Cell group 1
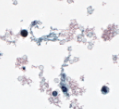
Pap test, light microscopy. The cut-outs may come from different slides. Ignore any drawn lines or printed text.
{"finding": "Candida spp.", "category": "organism"}
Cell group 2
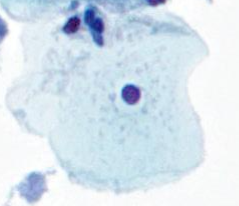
{"finding": "superficial squamous cell(s)", "category": "normal cellular component"}
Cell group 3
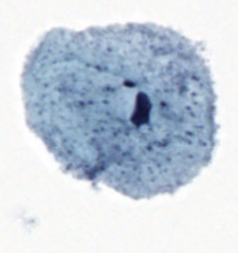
{"finding": "superficial squamous cell(s)", "category": "normal cellular component"}
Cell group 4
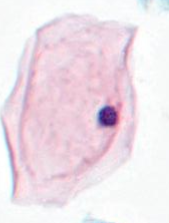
{"finding": "superficial squamous cell(s)", "category": "normal cellular component"}
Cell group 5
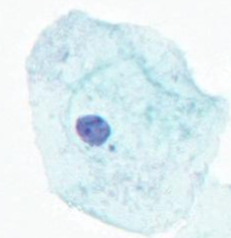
{"finding": "intermediate squamous cell(s)", "category": "normal cellular component"}